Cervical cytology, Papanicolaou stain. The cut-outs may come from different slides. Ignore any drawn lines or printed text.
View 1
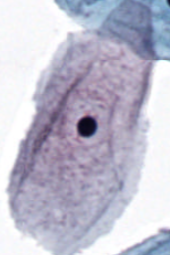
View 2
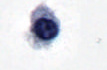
View 1: superficial squamous cell(s)
View 2: lymphocyte(s)